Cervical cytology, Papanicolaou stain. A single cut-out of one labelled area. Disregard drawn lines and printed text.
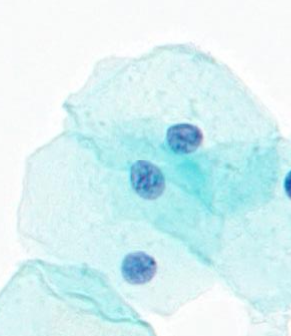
{"finding": "intermediate squamous cell(s)", "category": "normal cellular component"}